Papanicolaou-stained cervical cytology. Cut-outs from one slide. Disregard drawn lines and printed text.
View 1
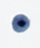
Finding: parabasal cell(s)
Category: normal cellular component
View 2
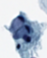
Finding: endocervical cell(s)
Category: normal cellular component
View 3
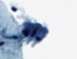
Finding: endocervical cell(s)
Category: normal cellular component